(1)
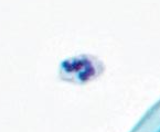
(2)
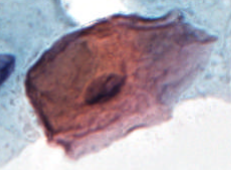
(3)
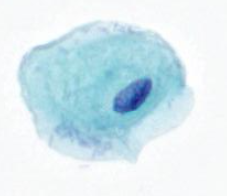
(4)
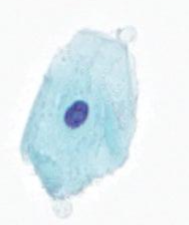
Gynecologic cytology (Pap test).
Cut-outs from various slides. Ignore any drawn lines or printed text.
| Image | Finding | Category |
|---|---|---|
| 1 | neutrophil(s) | - |
| 2 | superficial squamous cell(s) | normal cellular component |
| 3 | intermediate squamous cell(s) | normal cellular component |
| 4 | intermediate squamous cell(s) | normal cellular component |